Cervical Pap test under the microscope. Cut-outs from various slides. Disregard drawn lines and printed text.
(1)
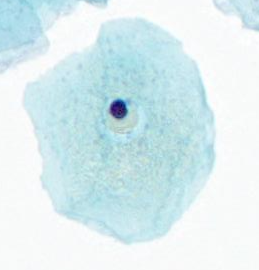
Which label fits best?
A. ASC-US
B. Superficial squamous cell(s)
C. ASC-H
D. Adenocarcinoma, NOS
B. Superficial squamous cell(s)
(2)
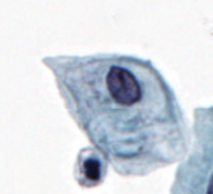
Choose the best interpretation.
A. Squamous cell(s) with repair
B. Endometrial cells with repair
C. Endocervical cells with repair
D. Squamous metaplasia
D. Squamous metaplasia